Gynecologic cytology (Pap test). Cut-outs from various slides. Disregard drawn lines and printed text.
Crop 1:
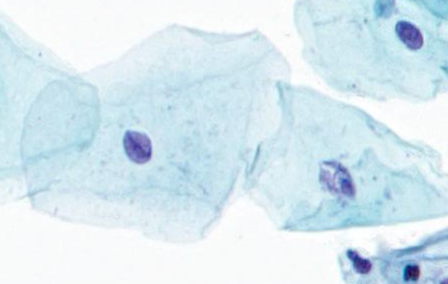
Finding: intermediate squamous cell(s)
Category: normal cellular component
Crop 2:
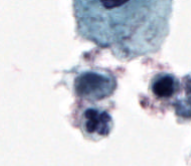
Finding: Trichomonas vaginalis
Category: organism
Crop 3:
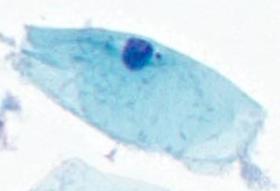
Finding: intermediate squamous cell(s)
Category: normal cellular component
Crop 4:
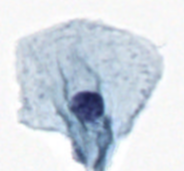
Finding: intermediate squamous cell(s)
Category: normal cellular component
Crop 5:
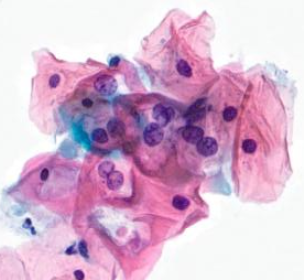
Finding: low-grade squamous intraepithelial lesion (LSIL)
Category: epithelial cell abnormality, squamous
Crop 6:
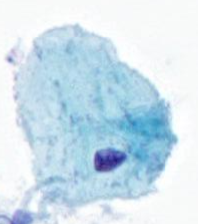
Finding: intermediate squamous cell(s)
Category: normal cellular component
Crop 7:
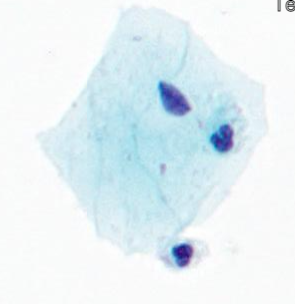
Finding: intermediate squamous cell(s)
Category: normal cellular component
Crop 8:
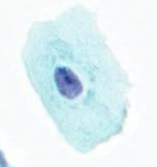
Finding: intermediate squamous cell(s)
Category: normal cellular component